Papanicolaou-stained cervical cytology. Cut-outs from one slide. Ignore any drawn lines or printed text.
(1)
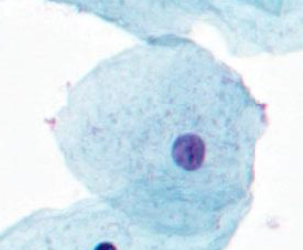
Finding: intermediate squamous cell(s)
Category: normal cellular component
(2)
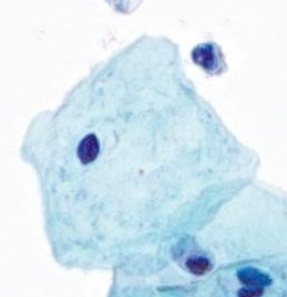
Finding: superficial squamous cell(s)
Category: normal cellular component